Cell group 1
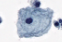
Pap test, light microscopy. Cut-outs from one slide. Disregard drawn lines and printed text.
Intermediate squamous cell(s).
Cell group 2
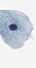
Seen here: intermediate squamous cell(s) (category: normal cellular component).
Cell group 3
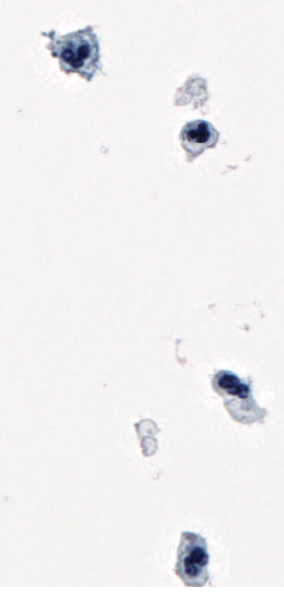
Read as neutrophil(s).
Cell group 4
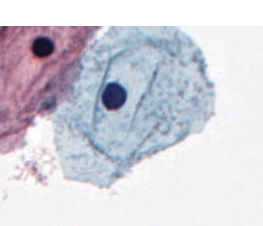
Read as intermediate squamous cell(s).
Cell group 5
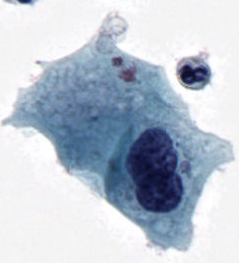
The finding here is atypical squamous cells of undetermined significance (ASC-US).
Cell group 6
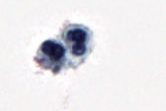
The finding here is neutrophil(s).